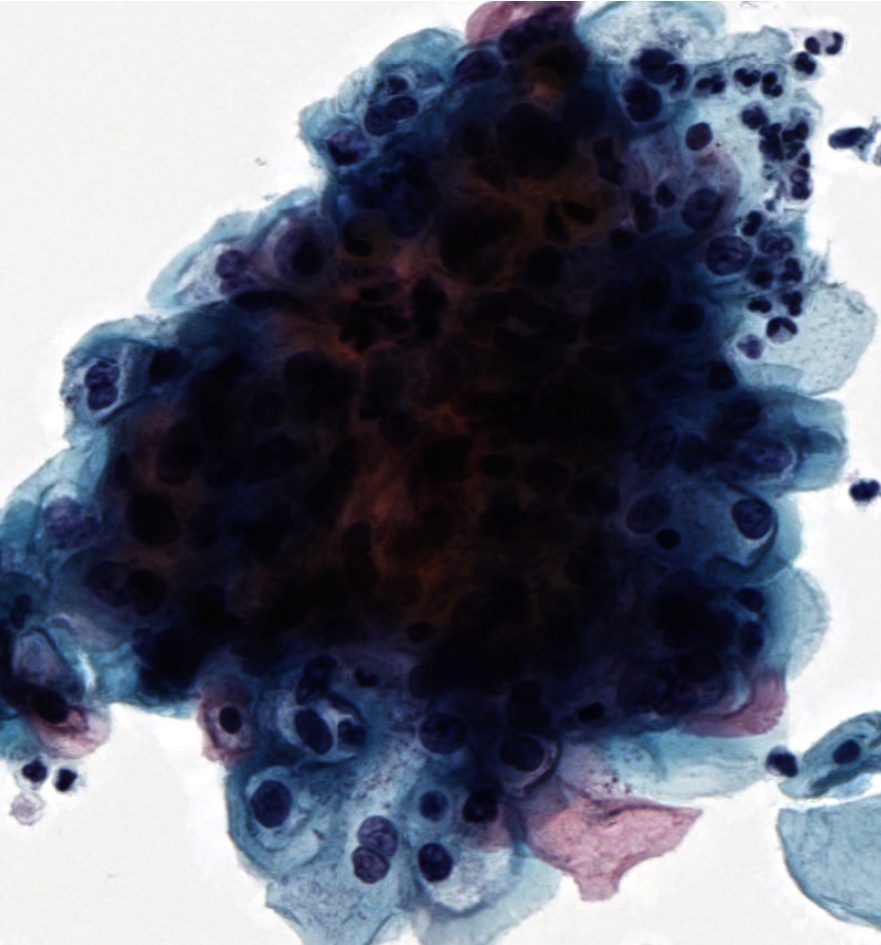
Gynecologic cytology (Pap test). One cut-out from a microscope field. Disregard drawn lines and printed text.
The finding here is low-grade squamous intraepithelial lesion (LSIL).